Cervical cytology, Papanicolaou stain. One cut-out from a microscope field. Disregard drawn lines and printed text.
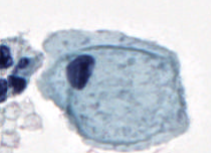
Intermediate squamous cell(s).